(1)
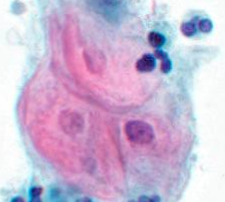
Gynecologic cytology (Pap test).
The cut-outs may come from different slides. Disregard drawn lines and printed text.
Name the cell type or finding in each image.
The finding here is superficial squamous cell(s).
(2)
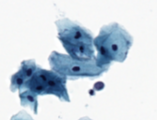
The finding here is intermediate squamous cell(s).
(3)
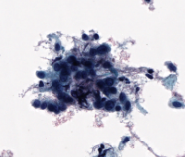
Squamous cell carcinoma. Category: epithelial cell abnormality, squamous.
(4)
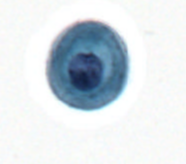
Read as parabasal cell(s).